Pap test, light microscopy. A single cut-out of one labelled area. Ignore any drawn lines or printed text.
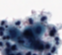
Parabasal cell(s).